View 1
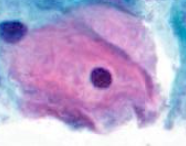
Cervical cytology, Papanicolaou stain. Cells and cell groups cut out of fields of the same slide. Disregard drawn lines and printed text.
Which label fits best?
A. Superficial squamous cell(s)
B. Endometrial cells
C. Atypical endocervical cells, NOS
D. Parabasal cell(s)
A. Superficial squamous cell(s)
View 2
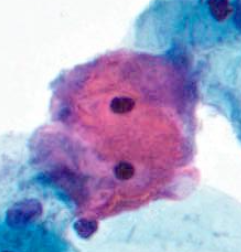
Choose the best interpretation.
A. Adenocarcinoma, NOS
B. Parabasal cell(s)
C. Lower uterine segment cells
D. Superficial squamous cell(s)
D. Superficial squamous cell(s)
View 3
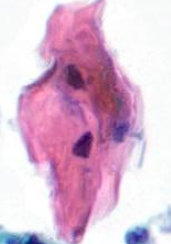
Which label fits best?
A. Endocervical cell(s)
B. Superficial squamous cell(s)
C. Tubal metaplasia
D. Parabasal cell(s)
B. Superficial squamous cell(s)